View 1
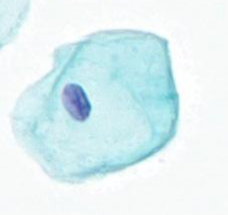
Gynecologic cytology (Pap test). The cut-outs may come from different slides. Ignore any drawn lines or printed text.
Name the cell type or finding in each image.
Read as intermediate squamous cell(s).
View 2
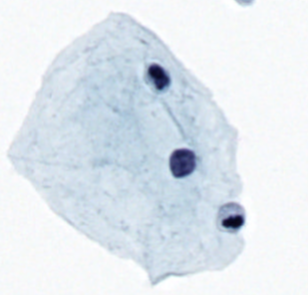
Read as intermediate squamous cell(s).
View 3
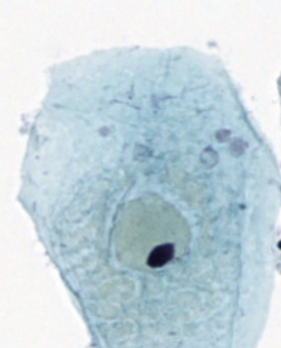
This shows superficial squamous cell(s).
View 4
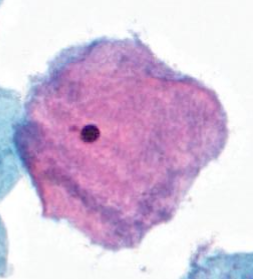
Read as Gardnerella vaginalis (shift in flora suggestive of bacterial vaginosis).
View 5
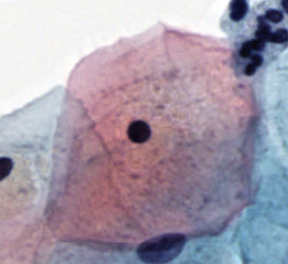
This shows superficial squamous cell(s).